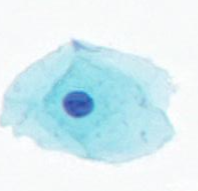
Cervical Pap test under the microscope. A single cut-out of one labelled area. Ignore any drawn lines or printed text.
The finding here is intermediate squamous cell(s).